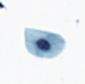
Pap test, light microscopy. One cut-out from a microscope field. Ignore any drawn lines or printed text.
Interpretation: intermediate squamous cell(s).